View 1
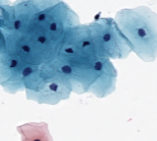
Pap test, light microscopy.
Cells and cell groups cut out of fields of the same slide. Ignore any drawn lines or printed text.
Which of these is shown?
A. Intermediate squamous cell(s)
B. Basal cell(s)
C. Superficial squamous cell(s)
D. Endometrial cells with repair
A. Intermediate squamous cell(s)
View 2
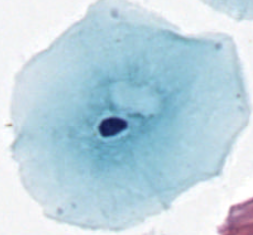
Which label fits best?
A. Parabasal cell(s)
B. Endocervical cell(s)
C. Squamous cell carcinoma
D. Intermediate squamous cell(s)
D. Intermediate squamous cell(s)
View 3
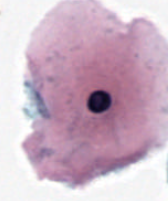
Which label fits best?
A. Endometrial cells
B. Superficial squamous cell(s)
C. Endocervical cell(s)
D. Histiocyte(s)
B. Superficial squamous cell(s)